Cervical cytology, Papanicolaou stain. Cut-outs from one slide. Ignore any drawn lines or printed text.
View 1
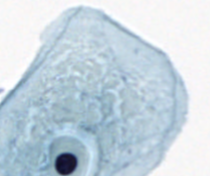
Read as superficial squamous cell(s).
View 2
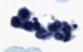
The finding here is high-grade squamous intraepithelial lesion (HSIL).
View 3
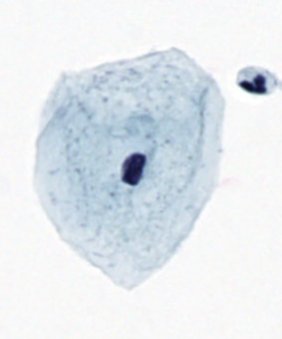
Read as intermediate squamous cell(s).